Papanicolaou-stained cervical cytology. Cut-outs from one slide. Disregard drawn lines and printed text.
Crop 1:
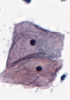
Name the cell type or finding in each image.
Seen here: superficial squamous cell(s) (category: normal cellular component).
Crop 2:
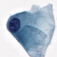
The finding here is ASC-US.
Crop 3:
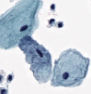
This shows intermediate squamous cell(s).
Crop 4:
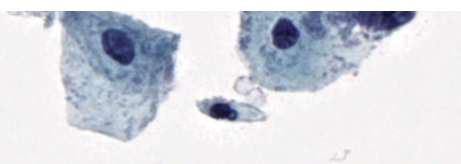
Squamous cell(s) with repair.
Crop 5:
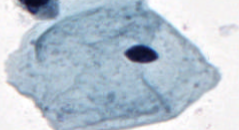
Intermediate squamous cell(s). Category: normal cellular component.